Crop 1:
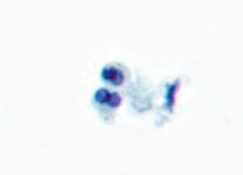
Pap test, light microscopy.
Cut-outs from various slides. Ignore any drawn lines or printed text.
Interpretation: polymorphonuclear neutrophil(s).
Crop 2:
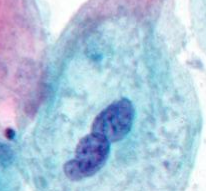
Interpretation: atypical squamous cells of undetermined significance (ASC-US).
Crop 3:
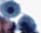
The finding here is parabasal cell(s).
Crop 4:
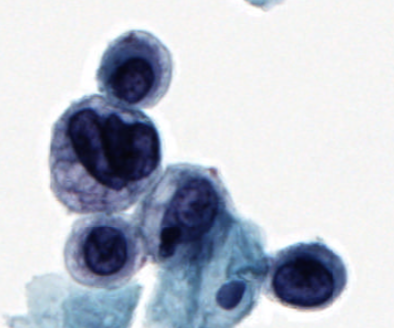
HSIL. Category: epithelial cell abnormality, squamous.